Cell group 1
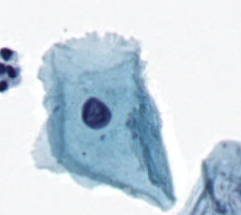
Gynecologic cytology (Pap test).
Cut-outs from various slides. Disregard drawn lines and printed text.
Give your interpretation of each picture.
Interpretation: intermediate squamous cell(s).
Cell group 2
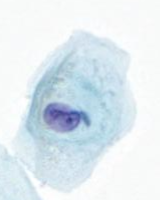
Intermediate squamous cell(s).
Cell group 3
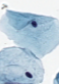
Interpretation: superficial squamous cell(s).